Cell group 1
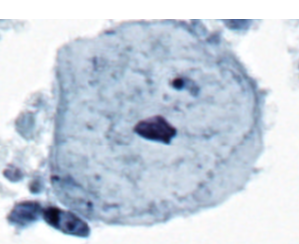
Papanicolaou-stained cervical cytology.
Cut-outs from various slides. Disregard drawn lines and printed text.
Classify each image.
Interpretation: superficial squamous cell(s).
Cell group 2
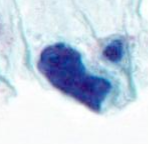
Read as squamous cell carcinoma.
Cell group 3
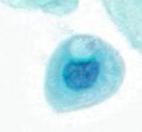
Squamous metaplasia. Category: non-neoplastic finding.
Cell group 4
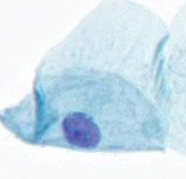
The finding here is intermediate squamous cell(s).
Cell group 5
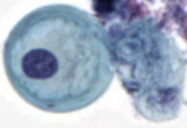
Read as parabasal cell(s).
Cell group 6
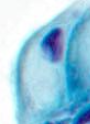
Read as superficial squamous cell(s).